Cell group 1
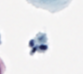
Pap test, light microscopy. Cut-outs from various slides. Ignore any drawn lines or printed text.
Interpretation: Trichomonas vaginalis.
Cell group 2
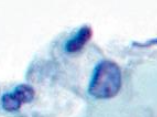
Endocervical cell(s).